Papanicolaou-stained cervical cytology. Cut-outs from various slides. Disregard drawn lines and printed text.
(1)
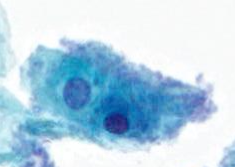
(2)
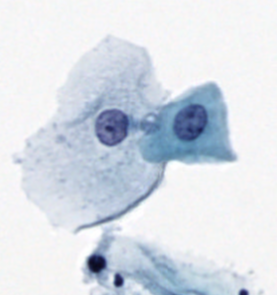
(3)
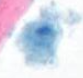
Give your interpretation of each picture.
Image 1: Gardnerella vaginalis (shift in flora suggestive of bacterial vaginosis)
Image 2: intermediate squamous cell(s)
Image 3: Trichomonas vaginalis